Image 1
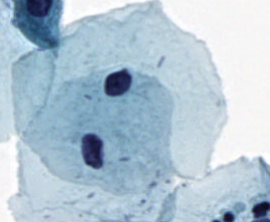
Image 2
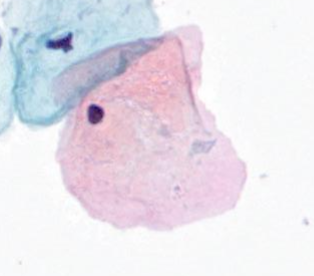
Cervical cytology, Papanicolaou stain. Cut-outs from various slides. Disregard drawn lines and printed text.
{"image_1": "superficial squamous cell(s)", "image_2": "superficial squamous cell(s)"}